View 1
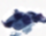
Papanicolaou-stained cervical cytology.
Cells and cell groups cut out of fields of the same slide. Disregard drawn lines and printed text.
This shows endocervical glandular cell(s).
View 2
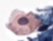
Interpretation: keratotic change.
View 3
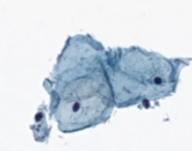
The finding here is superficial squamous cell(s).